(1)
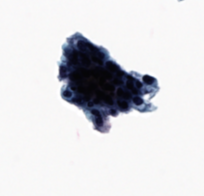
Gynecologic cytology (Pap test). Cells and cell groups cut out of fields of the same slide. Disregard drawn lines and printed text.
LSIL. Category: epithelial cell abnormality, squamous.
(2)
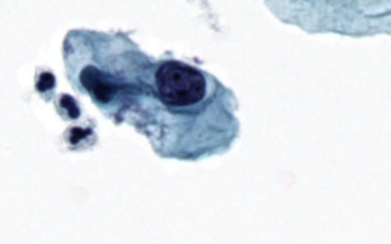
Read as LSIL.
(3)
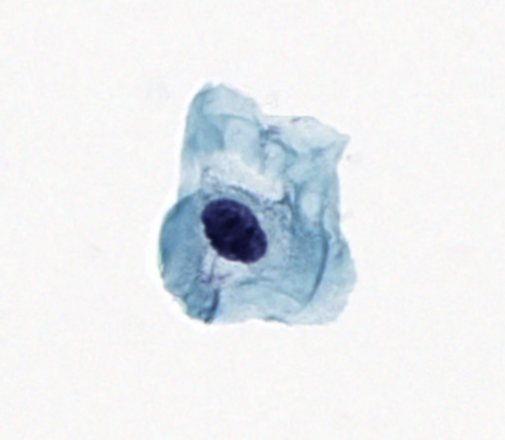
Interpretation: LSIL.
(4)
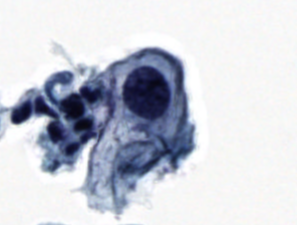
Read as LSIL.